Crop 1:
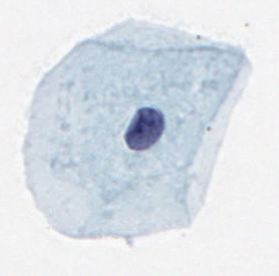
Pap test, light microscopy.
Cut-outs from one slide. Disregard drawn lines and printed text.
Finding: intermediate squamous cell(s)
Category: normal cellular component
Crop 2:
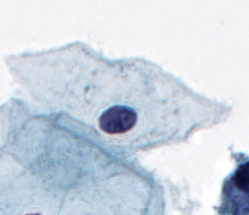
Finding: intermediate squamous cell(s)
Category: normal cellular component
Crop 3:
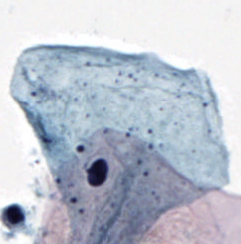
Finding: superficial squamous cell(s)
Category: normal cellular component